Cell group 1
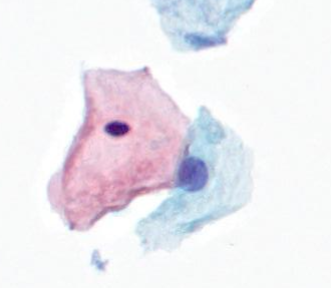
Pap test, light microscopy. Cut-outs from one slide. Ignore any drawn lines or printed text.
Seen here: superficial squamous cell(s) (category: normal cellular component).
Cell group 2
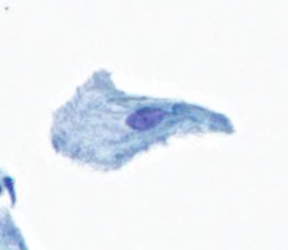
This shows Gardnerella vaginalis (shift in flora suggestive of bacterial vaginosis).